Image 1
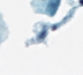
Papanicolaou-stained cervical cytology.
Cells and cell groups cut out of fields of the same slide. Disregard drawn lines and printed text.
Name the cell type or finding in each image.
Seen here: Trichomonas vaginalis (category: organism).
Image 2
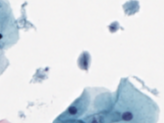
Read as Trichomonas vaginalis.
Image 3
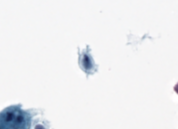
Interpretation: Trichomonas vaginalis.
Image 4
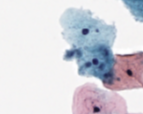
The finding here is Trichomonas vaginalis.
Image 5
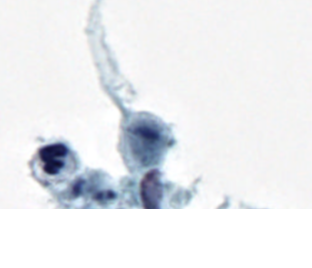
Interpretation: Trichomonas vaginalis.
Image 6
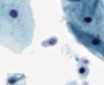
This shows Trichomonas vaginalis.
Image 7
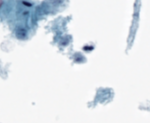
The finding here is Trichomonas vaginalis.
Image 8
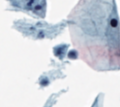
Trichomonas vaginalis. Category: organism.